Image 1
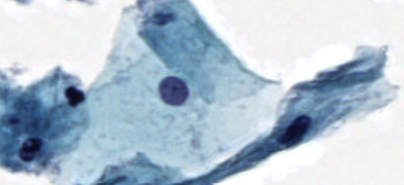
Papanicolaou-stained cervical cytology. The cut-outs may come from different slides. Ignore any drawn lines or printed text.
Seen here: intermediate squamous cell(s) (category: normal cellular component).
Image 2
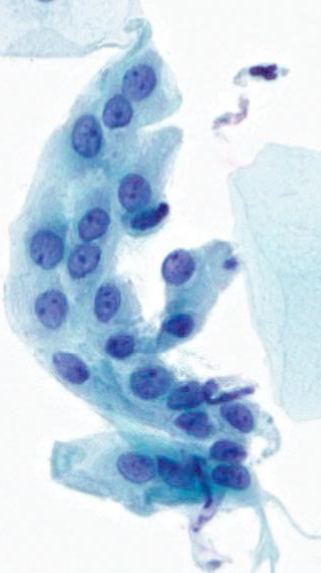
Squamous metaplasia.
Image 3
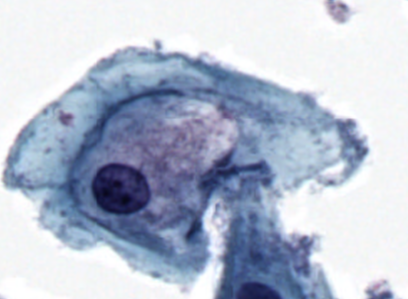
Interpretation: low-grade squamous intraepithelial lesion (LSIL).
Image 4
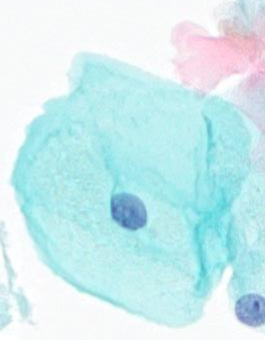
Intermediate squamous cell(s).